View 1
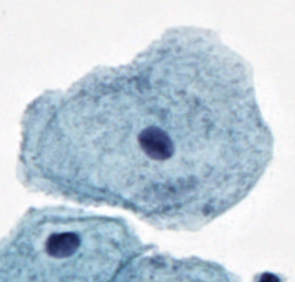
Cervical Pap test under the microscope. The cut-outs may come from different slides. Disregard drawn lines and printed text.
The finding here is intermediate squamous cell(s).
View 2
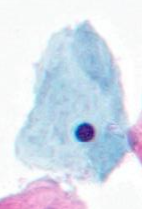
Superficial squamous cell(s). Category: normal cellular component.
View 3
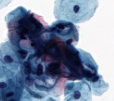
Low-grade squamous intraepithelial lesion (LSIL).
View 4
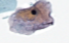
This shows superficial squamous cell(s).
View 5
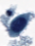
Read as atypical squamous cells, cannot exclude HSIL (ASC-H).
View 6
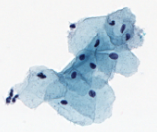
Interpretation: superficial squamous cell(s).